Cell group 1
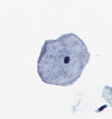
Cervical cytology, Papanicolaou stain.
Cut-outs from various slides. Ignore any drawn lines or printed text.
Shift in flora suggestive of bacterial vaginosis.
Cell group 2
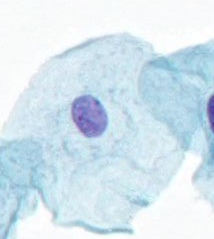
Intermediate squamous cell(s). Category: normal cellular component.
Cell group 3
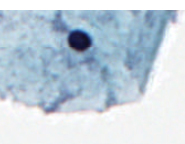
This shows superficial squamous cell(s).
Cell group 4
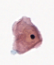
Superficial squamous cell(s). Category: normal cellular component.
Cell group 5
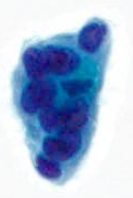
The finding here is atypical squamous cells, cannot exclude HSIL (ASC-H).
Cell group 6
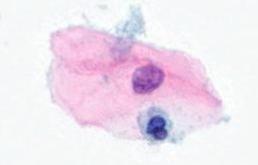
This shows superficial squamous cell(s).